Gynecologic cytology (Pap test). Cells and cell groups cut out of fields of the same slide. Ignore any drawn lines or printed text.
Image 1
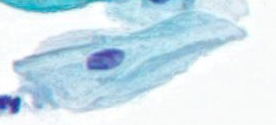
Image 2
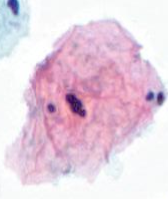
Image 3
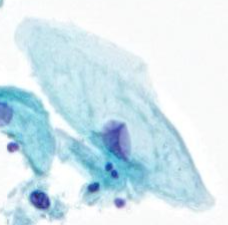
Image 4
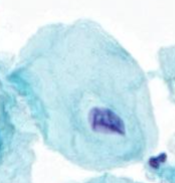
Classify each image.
Image 1: intermediate squamous cell(s)
Image 2: superficial squamous cell(s)
Image 3: intermediate squamous cell(s)
Image 4: intermediate squamous cell(s)